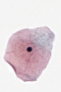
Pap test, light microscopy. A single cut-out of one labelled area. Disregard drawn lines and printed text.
Interpretation: superficial squamous cell(s).